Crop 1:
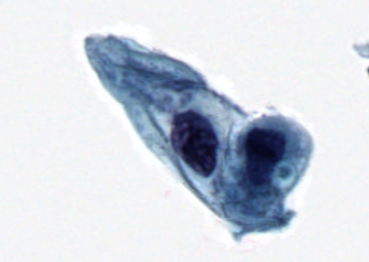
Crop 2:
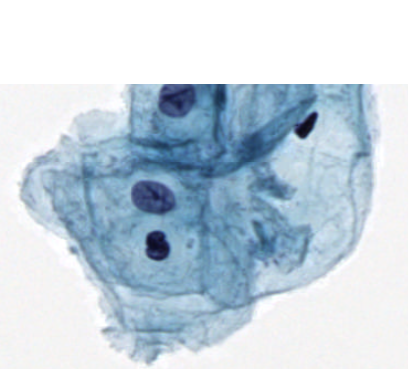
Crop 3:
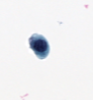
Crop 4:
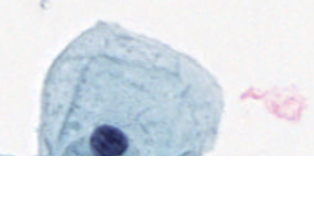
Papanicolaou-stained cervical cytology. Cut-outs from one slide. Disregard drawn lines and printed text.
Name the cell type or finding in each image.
Crop 1: HSIL
Crop 2: intermediate squamous cell(s)
Crop 3: ASC-H
Crop 4: intermediate squamous cell(s)